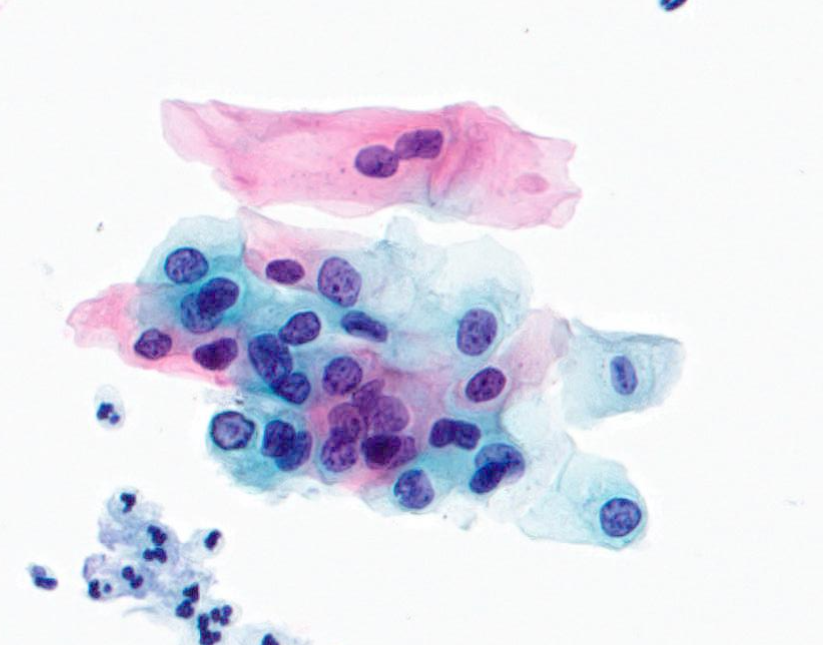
Pap test, light microscopy.
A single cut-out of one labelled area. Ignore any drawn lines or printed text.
The finding here is atypical squamous cells of undetermined significance (ASC-US).